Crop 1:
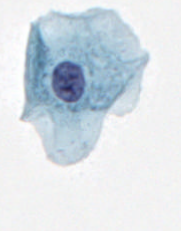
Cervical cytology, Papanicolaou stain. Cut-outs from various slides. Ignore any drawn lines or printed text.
{"finding": "intermediate squamous cell(s)", "category": "normal cellular component"}
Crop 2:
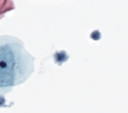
{"finding": "Trichomonas vaginalis", "category": "organism"}
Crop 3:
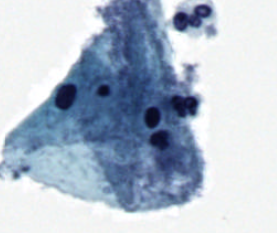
{"finding": "superficial squamous cell(s)", "category": "normal cellular component"}
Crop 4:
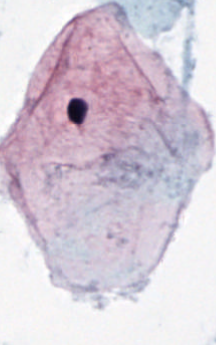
{"finding": "superficial squamous cell(s)", "category": "normal cellular component"}
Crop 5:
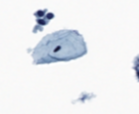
{"finding": "superficial squamous cell(s)", "category": "normal cellular component"}